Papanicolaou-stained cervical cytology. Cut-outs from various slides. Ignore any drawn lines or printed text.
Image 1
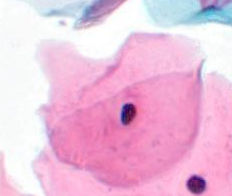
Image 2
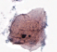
Image 1: superficial squamous cell(s)
Image 2: superficial squamous cell(s)